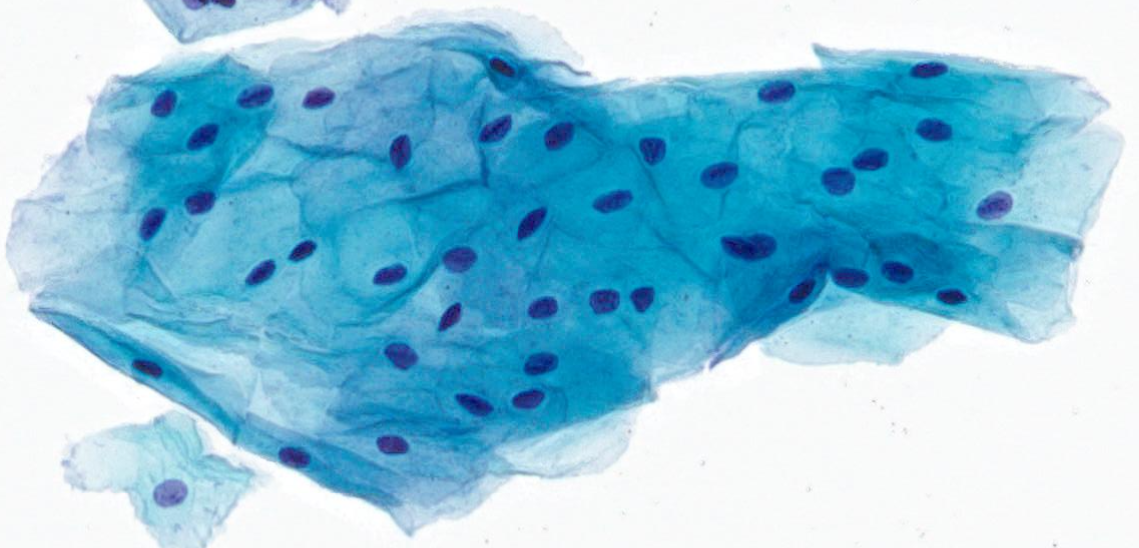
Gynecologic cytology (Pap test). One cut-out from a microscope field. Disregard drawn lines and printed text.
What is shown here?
Interpretation: intermediate squamous cell(s).